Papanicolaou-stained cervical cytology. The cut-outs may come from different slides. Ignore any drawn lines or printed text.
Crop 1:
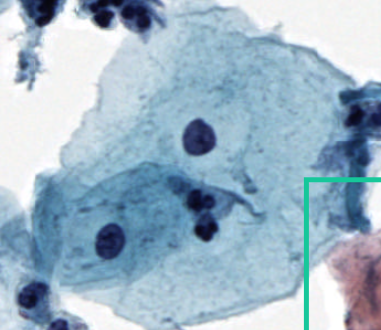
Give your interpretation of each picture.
This shows intermediate squamous cell(s).
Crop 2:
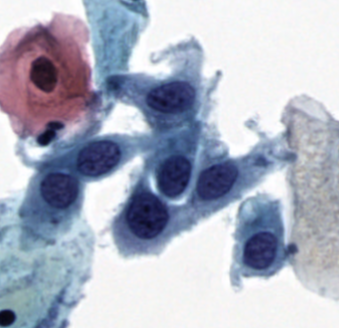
This shows squamous metaplasia.
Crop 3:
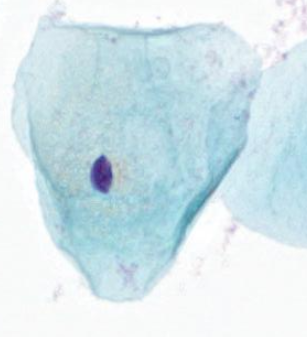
This shows superficial squamous cell(s).